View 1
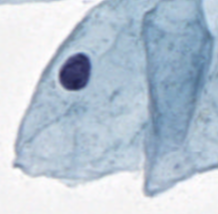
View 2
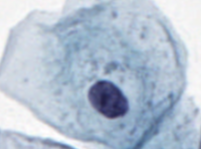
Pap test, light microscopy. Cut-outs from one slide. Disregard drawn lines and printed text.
{"view_1": "intermediate squamous cell(s)", "view_2": "intermediate squamous cell(s)"}